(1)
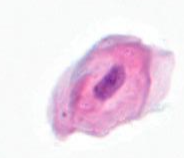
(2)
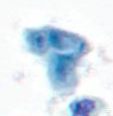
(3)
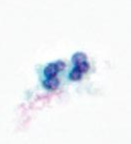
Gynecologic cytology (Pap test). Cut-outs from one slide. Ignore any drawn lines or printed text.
Image 1: intermediate squamous cell(s)
Image 2: Trichomonas vaginalis
Image 3: neutrophil(s)